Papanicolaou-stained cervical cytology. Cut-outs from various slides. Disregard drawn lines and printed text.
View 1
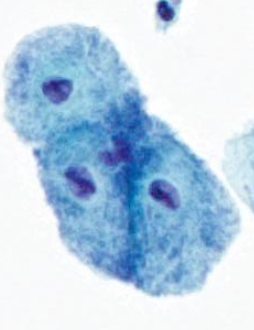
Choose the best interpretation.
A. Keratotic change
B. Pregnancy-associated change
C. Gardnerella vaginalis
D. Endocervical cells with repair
C. Gardnerella vaginalis
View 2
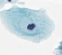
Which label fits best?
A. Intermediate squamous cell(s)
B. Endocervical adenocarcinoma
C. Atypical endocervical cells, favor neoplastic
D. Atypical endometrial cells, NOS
A. Intermediate squamous cell(s)